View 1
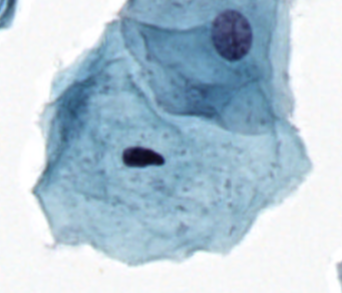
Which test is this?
Gynecologic cytology (Pap test).
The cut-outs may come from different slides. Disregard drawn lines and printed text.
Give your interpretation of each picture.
Seen here: superficial squamous cell(s) (category: normal cellular component).
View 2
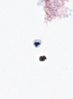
Interpretation: neutrophil(s).
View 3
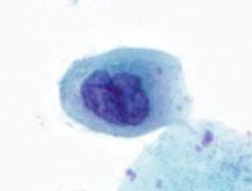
Interpretation: ASC-H.
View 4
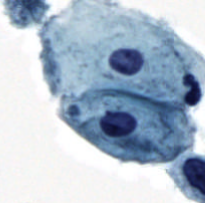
Seen here: intermediate squamous cell(s) (category: normal cellular component).